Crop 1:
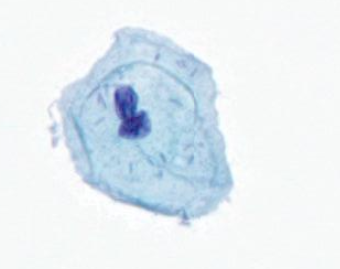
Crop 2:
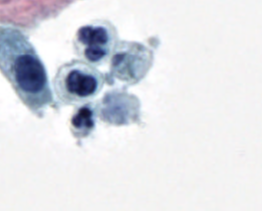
Cervical cytology, Papanicolaou stain.
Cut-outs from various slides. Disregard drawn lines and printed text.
Crop 1: intermediate squamous cell(s)
Crop 2: Trichomonas vaginalis